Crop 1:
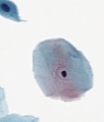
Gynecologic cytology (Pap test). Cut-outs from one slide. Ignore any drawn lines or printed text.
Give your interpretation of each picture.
Superficial squamous cell(s). Category: normal cellular component.
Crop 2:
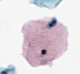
Seen here: superficial squamous cell(s) (category: normal cellular component).
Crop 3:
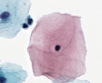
Superficial squamous cell(s). Category: normal cellular component.
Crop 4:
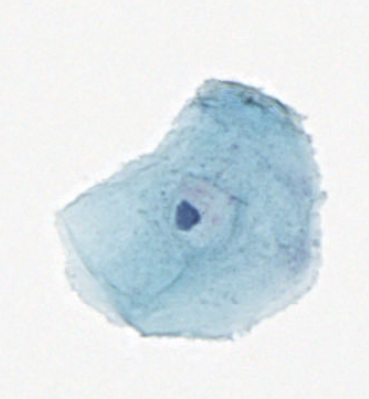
Interpretation: superficial squamous cell(s).
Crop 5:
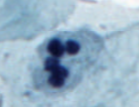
Interpretation: neutrophil(s).
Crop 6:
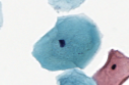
Superficial squamous cell(s). Category: normal cellular component.